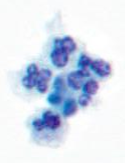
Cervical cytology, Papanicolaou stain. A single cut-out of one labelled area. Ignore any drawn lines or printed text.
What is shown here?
The finding here is polymorphonuclear neutrophil(s).